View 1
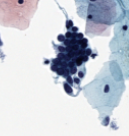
Papanicolaou-stained cervical cytology.
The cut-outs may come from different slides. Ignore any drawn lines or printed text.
This shows atypical glandular cells, favor neoplastic (AGC-FN).
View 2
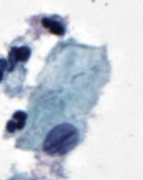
Read as intermediate squamous cell(s).
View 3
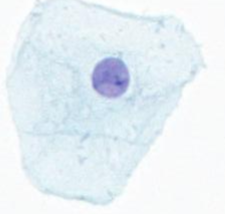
Intermediate squamous cell(s).
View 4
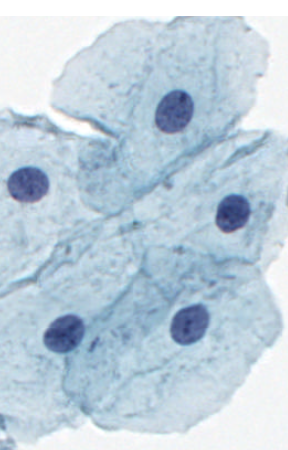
Intermediate squamous cell(s). Category: normal cellular component.
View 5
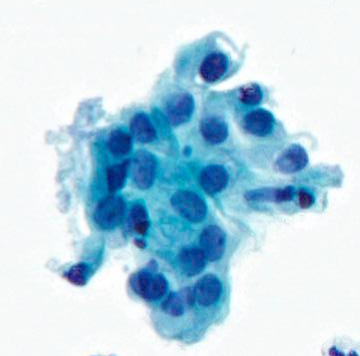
Endocervical glandular cell(s). Category: normal cellular component.
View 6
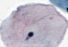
Read as superficial squamous cell(s).